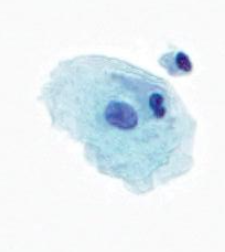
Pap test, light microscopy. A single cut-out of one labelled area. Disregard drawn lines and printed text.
Atypical squamous cells of undetermined significance (ASC-US). Category: epithelial cell abnormality, squamous.